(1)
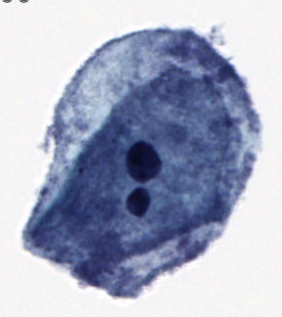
Cervical cytology, Papanicolaou stain.
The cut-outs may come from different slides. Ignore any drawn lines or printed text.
Shift in flora suggestive of bacterial vaginosis. Category: organism.
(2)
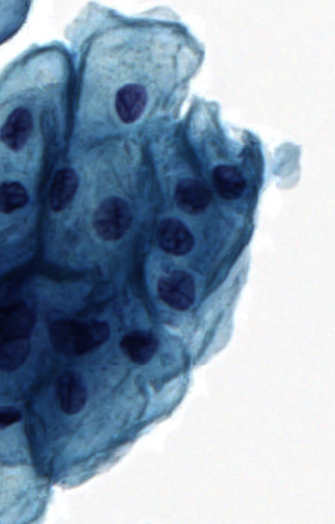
Atypical squamous cells of undetermined significance (ASC-US).
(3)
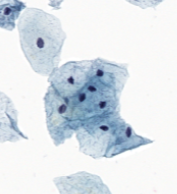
Intermediate squamous cell(s). Category: normal cellular component.
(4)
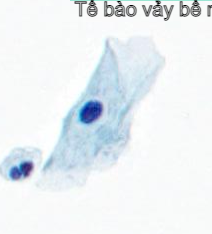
The finding here is superficial squamous cell(s).